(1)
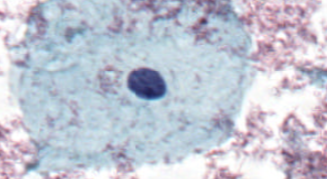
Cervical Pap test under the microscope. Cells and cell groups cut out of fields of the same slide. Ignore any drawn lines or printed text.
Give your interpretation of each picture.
Intermediate squamous cell(s). Category: normal cellular component.
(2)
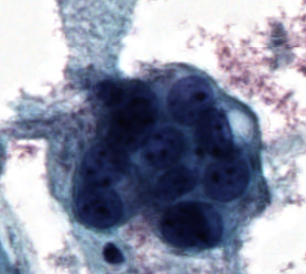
Endocervical adenocarcinoma.
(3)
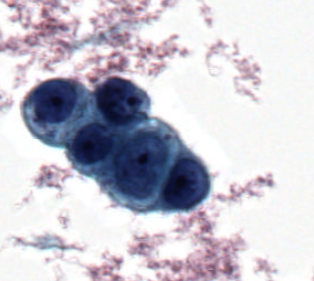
Endocervical adenocarcinoma. Category: epithelial cell abnormality, glandular.
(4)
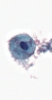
Read as squamous metaplasia.
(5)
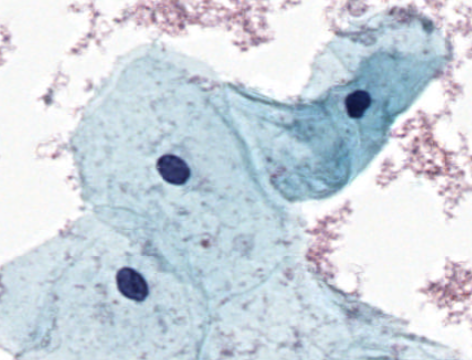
Interpretation: intermediate squamous cell(s).
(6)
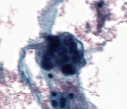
The finding here is endocervical adenocarcinoma.